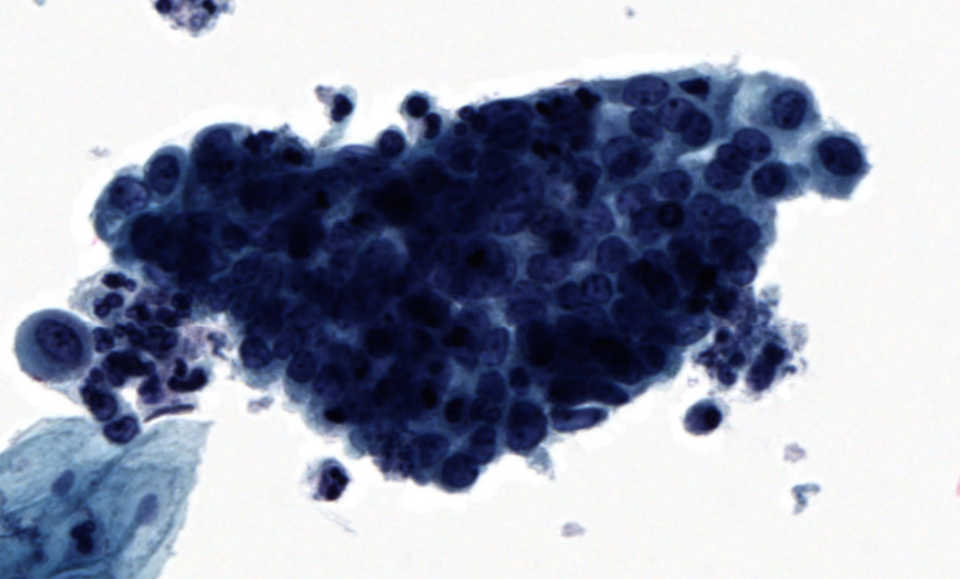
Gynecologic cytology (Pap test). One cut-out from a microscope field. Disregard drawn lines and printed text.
HSIL.